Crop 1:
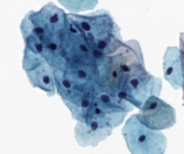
Papanicolaou-stained cervical cytology.
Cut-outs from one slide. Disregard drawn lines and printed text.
Read as intermediate squamous cell(s).
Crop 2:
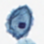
Interpretation: pregnancy-associated change.
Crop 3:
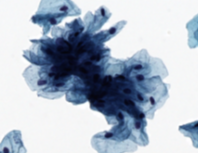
This shows intermediate squamous cell(s).